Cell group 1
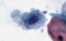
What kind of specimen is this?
Cervical cytology, Papanicolaou stain.
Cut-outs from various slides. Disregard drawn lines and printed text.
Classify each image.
Parabasal cell(s). Category: normal cellular component.
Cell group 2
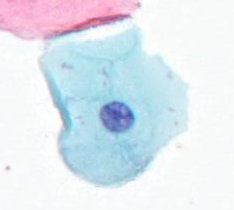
Read as intermediate squamous cell(s).
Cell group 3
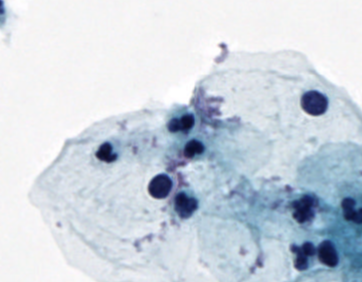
This shows superficial squamous cell(s).
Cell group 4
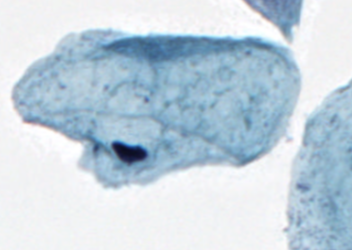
Interpretation: superficial squamous cell(s).
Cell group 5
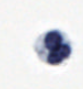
This shows neutrophil(s).
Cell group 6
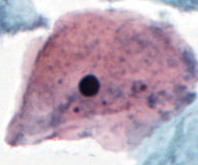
Superficial squamous cell(s).